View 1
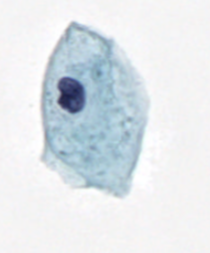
Pap test, light microscopy.
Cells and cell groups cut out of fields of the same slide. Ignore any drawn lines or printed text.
{"finding": "intermediate squamous cell(s)", "category": "normal cellular component"}
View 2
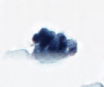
{"finding": "endocervical cell(s)", "category": "normal cellular component"}